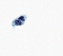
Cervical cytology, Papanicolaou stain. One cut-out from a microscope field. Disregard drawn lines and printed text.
Interpretation: neutrophil(s).